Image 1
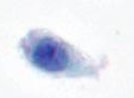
Papanicolaou-stained cervical cytology.
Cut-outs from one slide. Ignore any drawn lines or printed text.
Read as endocervical glandular cell(s).
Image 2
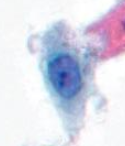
The finding here is endocervical glandular cell(s).
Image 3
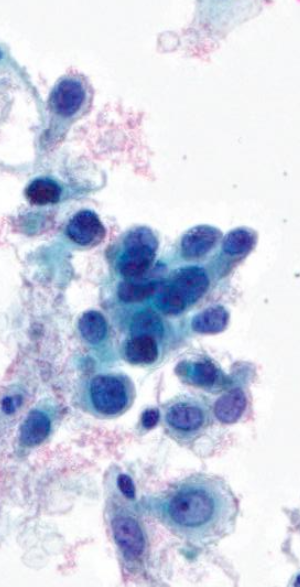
The finding here is endocervical glandular cell(s).
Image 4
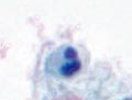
Read as polymorphonuclear neutrophil(s).
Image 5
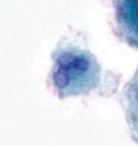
Read as polymorphonuclear neutrophil(s).
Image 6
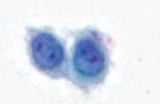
The finding here is endocervical glandular cell(s).